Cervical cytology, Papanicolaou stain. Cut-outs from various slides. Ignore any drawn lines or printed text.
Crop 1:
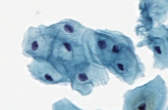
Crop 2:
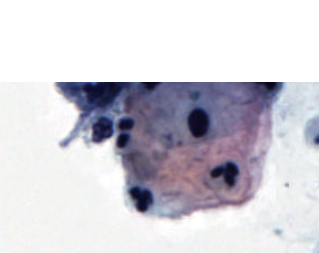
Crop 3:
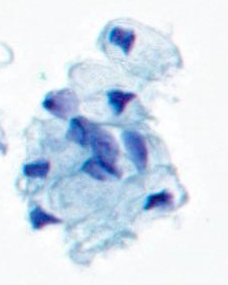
Crop 1: intermediate squamous cell(s)
Crop 2: superficial squamous cell(s)
Crop 3: endocervical glandular cell(s)